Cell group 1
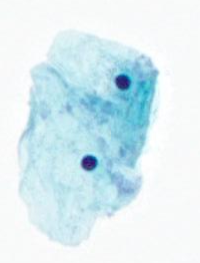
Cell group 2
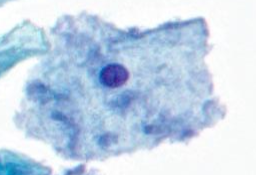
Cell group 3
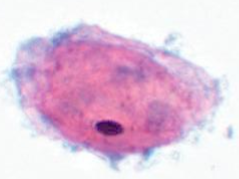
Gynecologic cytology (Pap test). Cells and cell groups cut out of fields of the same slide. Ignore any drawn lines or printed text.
Cell group 1: superficial squamous cell(s)
Cell group 2: Gardnerella vaginalis (shift in flora suggestive of bacterial vaginosis)
Cell group 3: superficial squamous cell(s)